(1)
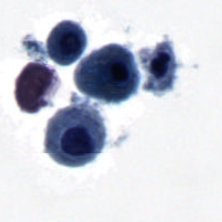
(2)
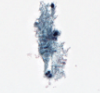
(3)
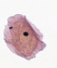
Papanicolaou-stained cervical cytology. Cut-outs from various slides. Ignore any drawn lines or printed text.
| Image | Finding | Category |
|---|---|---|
| 1 | parabasal cell(s) | normal cellular component |
| 2 | Candida spp. | organism |
| 3 | superficial squamous cell(s) | normal cellular component |